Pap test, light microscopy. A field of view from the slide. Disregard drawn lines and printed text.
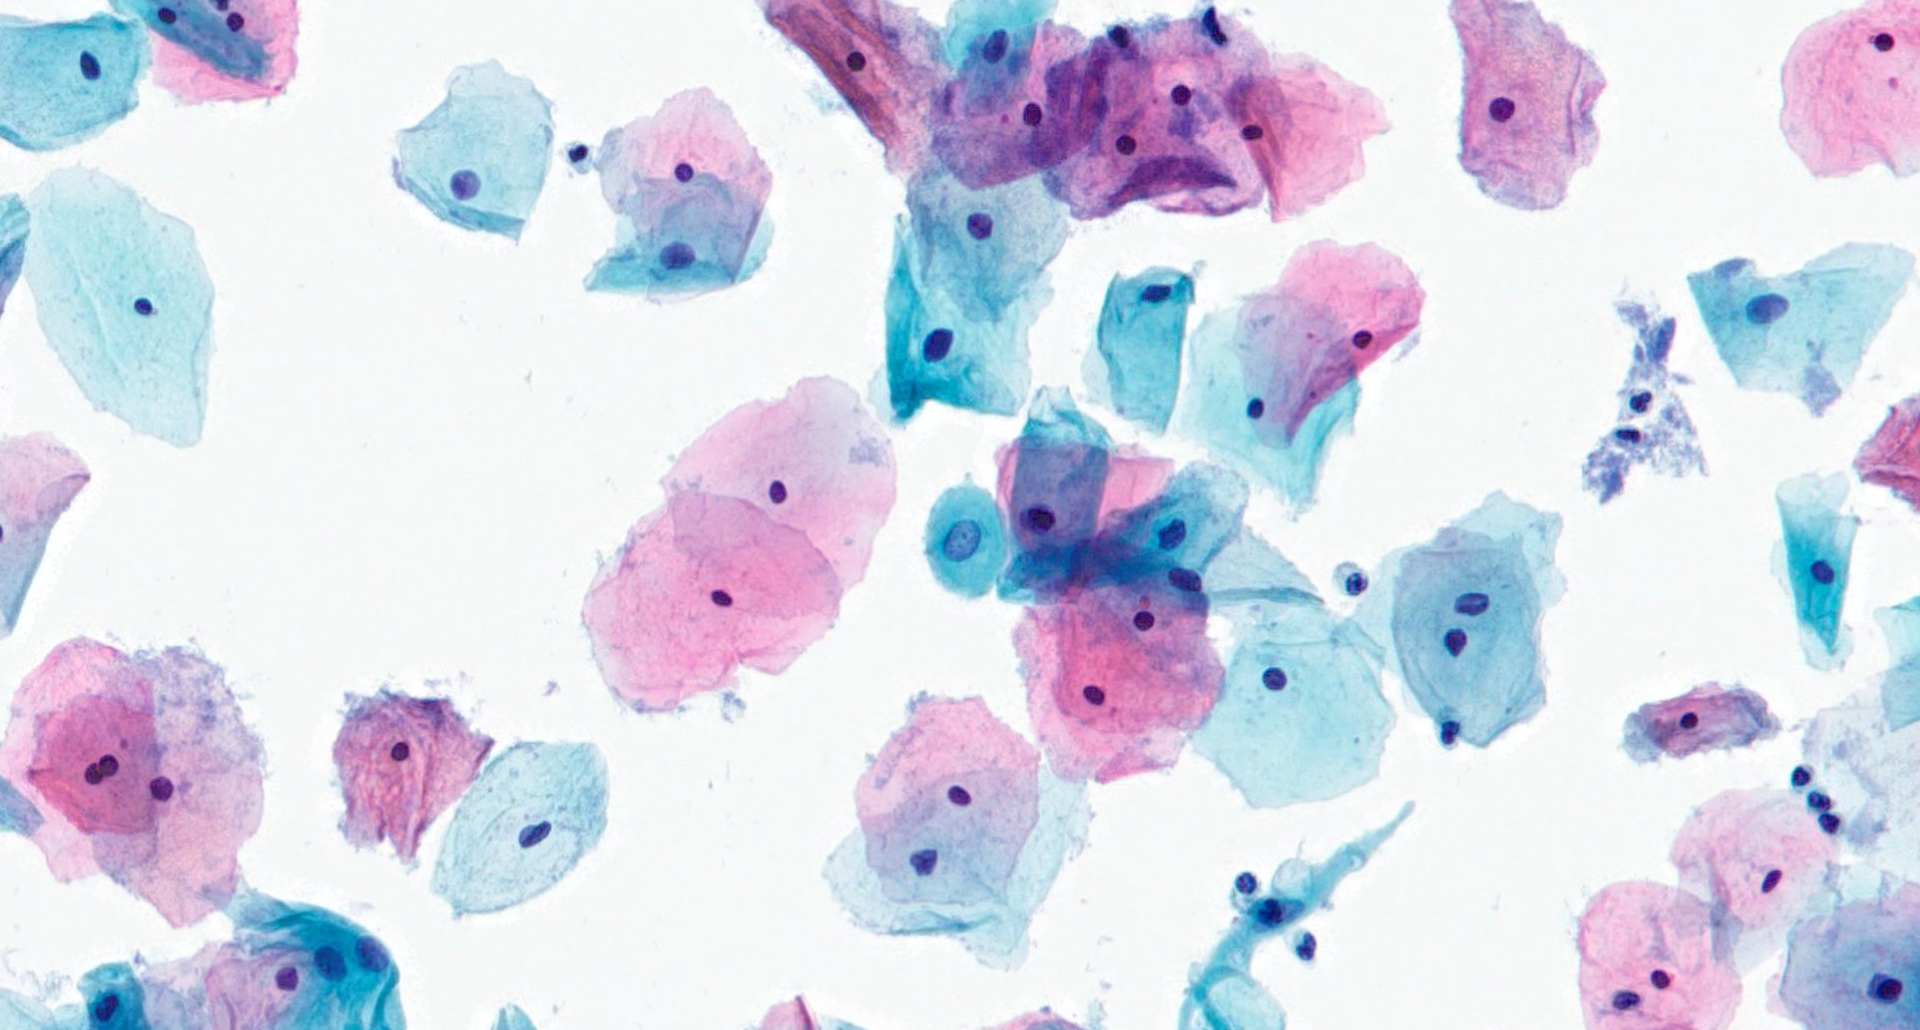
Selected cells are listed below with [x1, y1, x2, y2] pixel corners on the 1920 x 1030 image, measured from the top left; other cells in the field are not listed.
- [11, 164, 255, 448]: superficial squamous cell(s)
- [313, 672, 618, 920]: superficial squamous cell(s)
- [359, 38, 796, 315]: intermediate squamous cell(s)
- [555, 365, 896, 708]: superficial squamous cell(s)
- [821, 685, 1099, 947]: superficial squamous cell(s)
- [907, 476, 1015, 602]: parabasal cell(s)
- [1081, 223, 1442, 527]: superficial squamous cell(s)
- [1329, 485, 1590, 749]: intermediate squamous cell(s)
- [1608, 661, 1789, 771]: superficial squamous cell(s)
- [1690, 221, 1904, 415]: intermediate squamous cell(s)